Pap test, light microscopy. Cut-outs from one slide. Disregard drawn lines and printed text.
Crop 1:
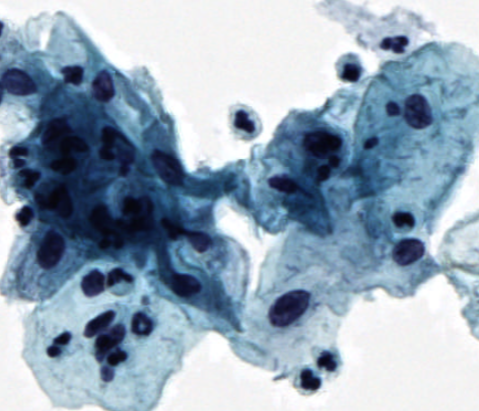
This shows intermediate squamous cell(s).
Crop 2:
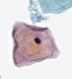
Interpretation: superficial squamous cell(s).
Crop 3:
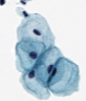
Intermediate squamous cell(s). Category: normal cellular component.